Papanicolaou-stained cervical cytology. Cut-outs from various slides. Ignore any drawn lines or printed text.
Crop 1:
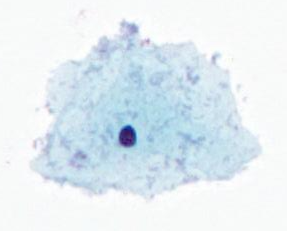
Read as Gardnerella vaginalis.
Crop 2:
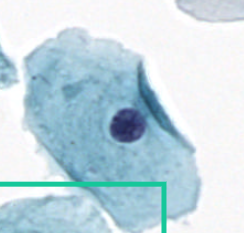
This shows intermediate squamous cell(s).
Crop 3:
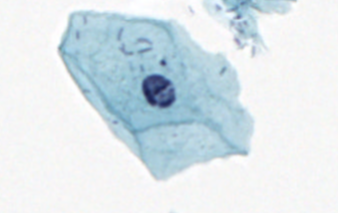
Read as intermediate squamous cell(s).
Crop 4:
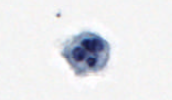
Read as neutrophil(s).
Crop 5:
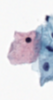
Read as superficial squamous cell(s).
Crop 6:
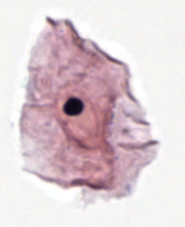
The finding here is superficial squamous cell(s).